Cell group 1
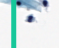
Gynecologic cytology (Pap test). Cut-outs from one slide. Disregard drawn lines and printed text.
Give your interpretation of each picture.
The finding here is neutrophil(s).
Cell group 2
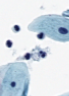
Neutrophil(s).
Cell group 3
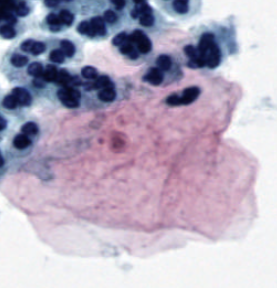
Interpretation: superficial squamous cell(s).
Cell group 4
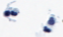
Read as neutrophil(s).
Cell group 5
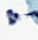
This shows neutrophil(s).